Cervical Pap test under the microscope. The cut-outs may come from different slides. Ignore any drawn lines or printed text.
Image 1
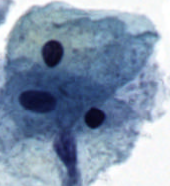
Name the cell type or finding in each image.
Interpretation: superficial squamous cell(s).
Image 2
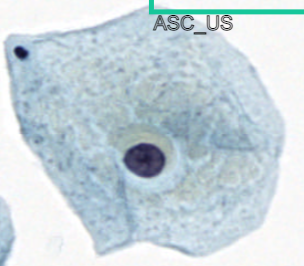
Seen here: intermediate squamous cell(s) (category: normal cellular component).
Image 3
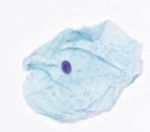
Intermediate squamous cell(s).
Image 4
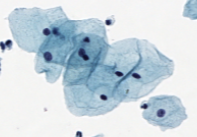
This shows intermediate squamous cell(s).
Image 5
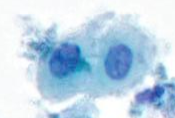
Squamous metaplasia.
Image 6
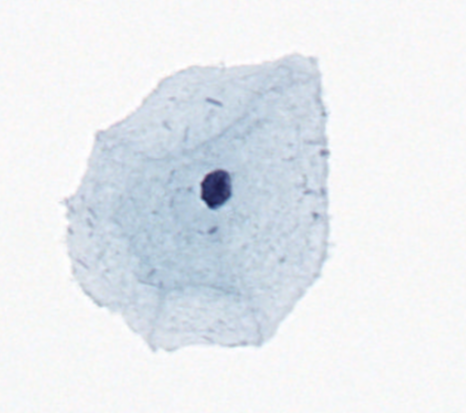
Intermediate squamous cell(s). Category: normal cellular component.